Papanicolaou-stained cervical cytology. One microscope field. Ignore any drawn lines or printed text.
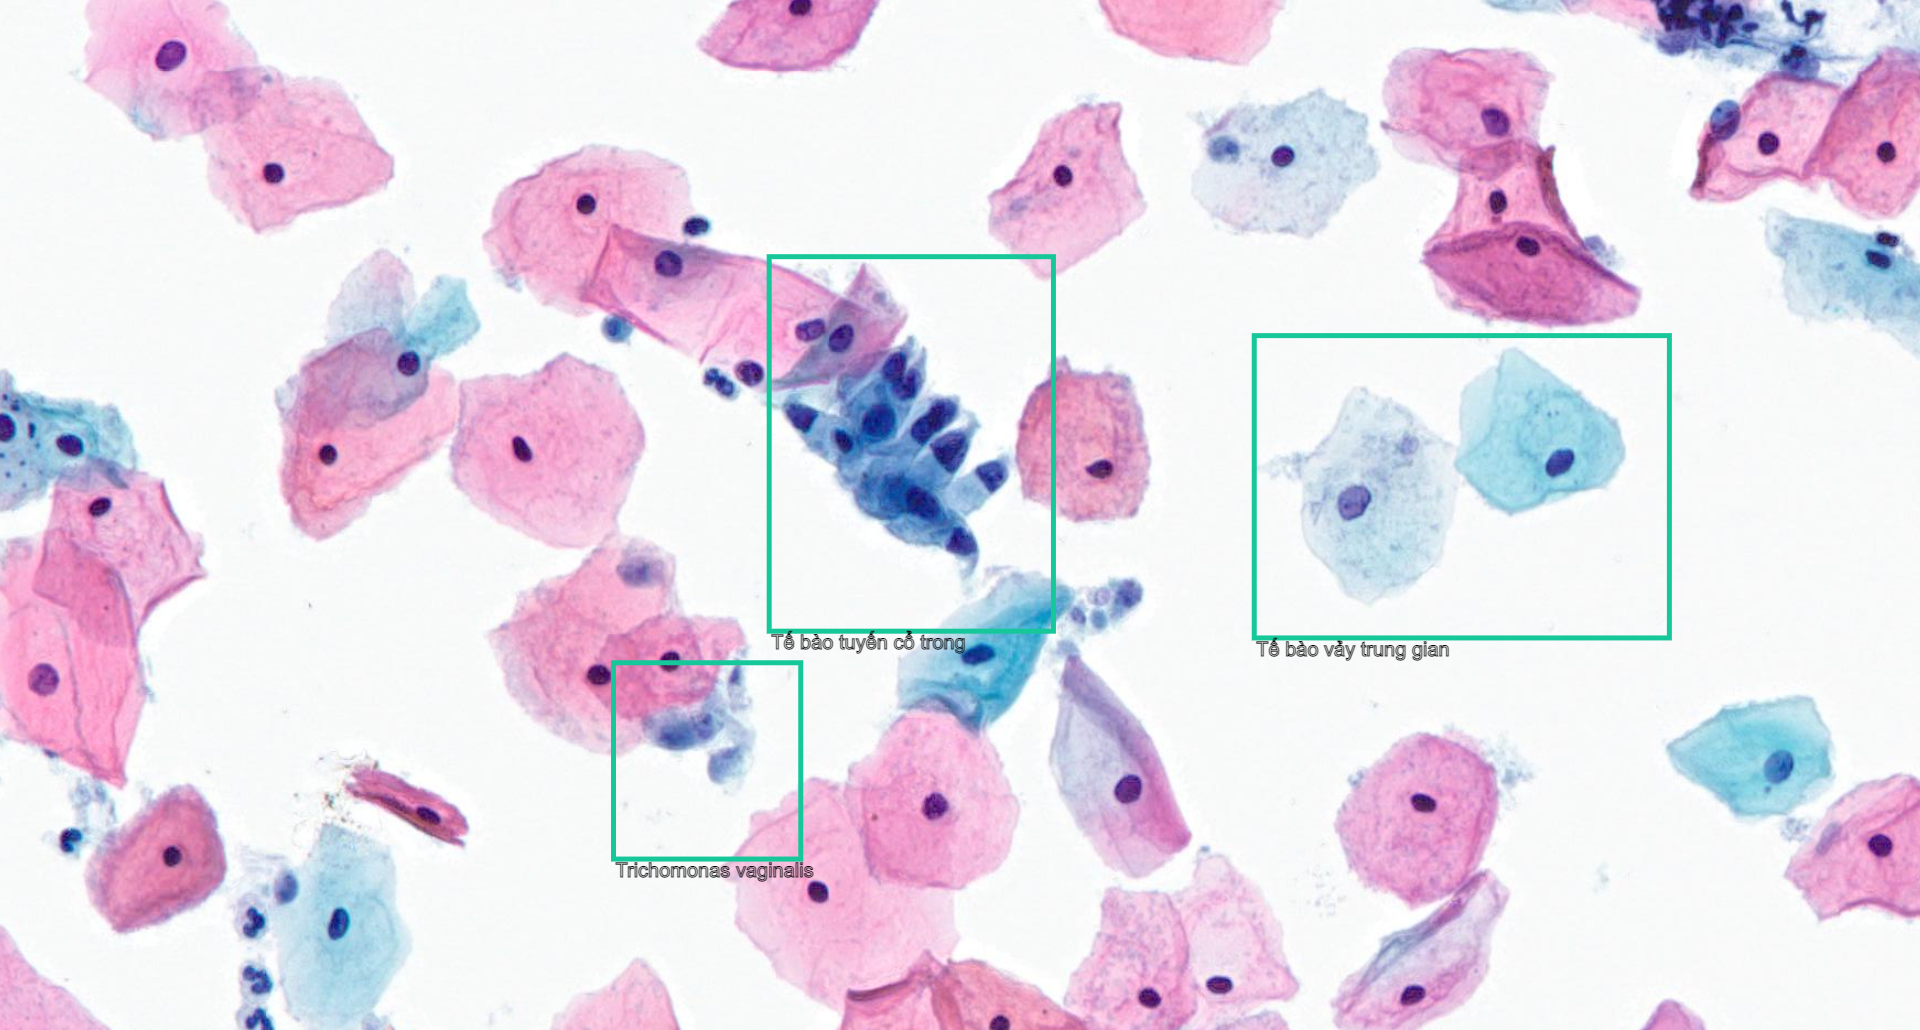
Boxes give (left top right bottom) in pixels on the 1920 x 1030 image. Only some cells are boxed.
1. Superficial squamous cell(s): (68 733 257 976)
2. Trichomonas vaginalis: (614 663 801 859)
3. Endocervical glandular cell(s): (769 257 1053 631)
4. Intermediate squamous cell(s): (1254 336 1669 638)
5. Intermediate squamous cell(s): (1658 665 1863 859)